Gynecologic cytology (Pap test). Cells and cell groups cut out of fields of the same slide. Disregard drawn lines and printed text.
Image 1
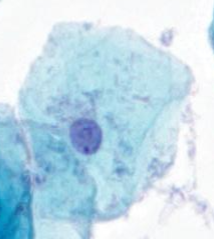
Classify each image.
The finding here is intermediate squamous cell(s).
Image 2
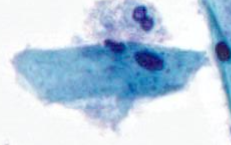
Interpretation: Gardnerella vaginalis.